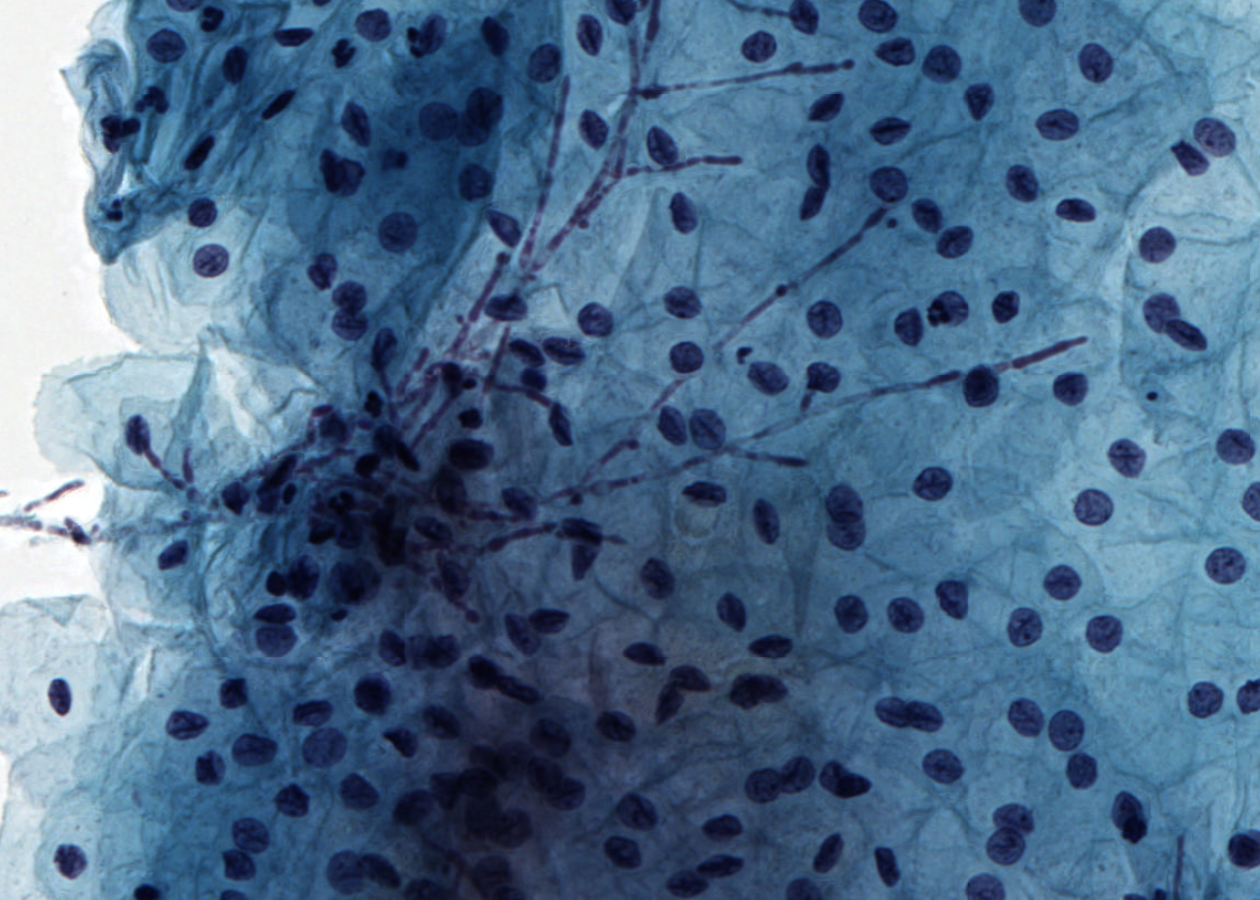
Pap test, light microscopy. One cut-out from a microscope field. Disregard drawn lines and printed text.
{"finding": "Candida spp.", "category": "organism"}